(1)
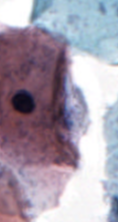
Gynecologic cytology (Pap test).
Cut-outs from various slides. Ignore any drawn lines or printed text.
Superficial squamous cell(s). Category: normal cellular component.
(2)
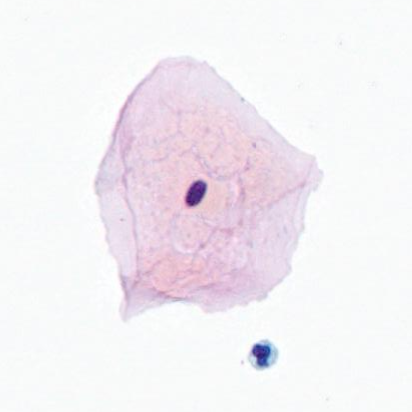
Interpretation: superficial squamous cell(s).
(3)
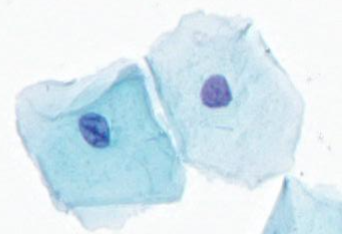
Intermediate squamous cell(s).